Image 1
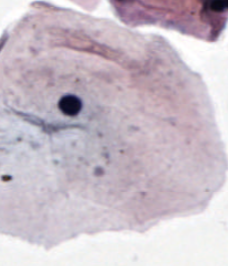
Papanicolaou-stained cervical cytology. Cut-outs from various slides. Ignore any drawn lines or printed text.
Finding: superficial squamous cell(s)
Category: normal cellular component
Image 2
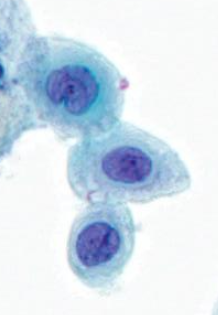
Finding: HSIL
Category: epithelial cell abnormality, squamous
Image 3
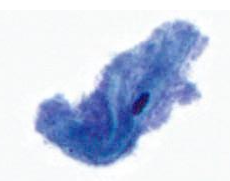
Finding: Gardnerella vaginalis
Category: organism
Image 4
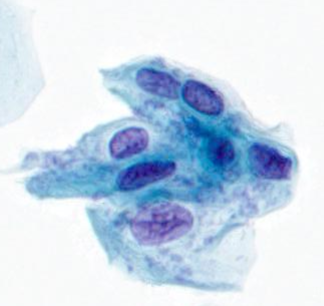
Finding: LSIL
Category: epithelial cell abnormality, squamous
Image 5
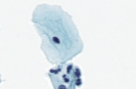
Finding: intermediate squamous cell(s)
Category: normal cellular component
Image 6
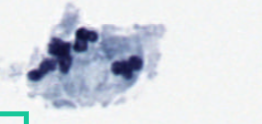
Finding: neutrophil(s)
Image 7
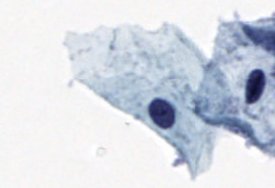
Finding: intermediate squamous cell(s)
Category: normal cellular component
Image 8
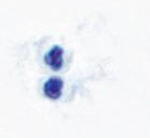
Finding: histiocyte(s)